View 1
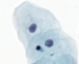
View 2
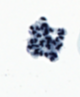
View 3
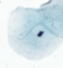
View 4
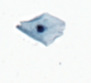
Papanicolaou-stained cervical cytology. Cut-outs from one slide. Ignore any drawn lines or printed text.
{"view_1": "intermediate squamous cell(s)", "view_2": "neutrophil(s)", "view_3": "superficial squamous cell(s)", "view_4": "superficial squamous cell(s)"}